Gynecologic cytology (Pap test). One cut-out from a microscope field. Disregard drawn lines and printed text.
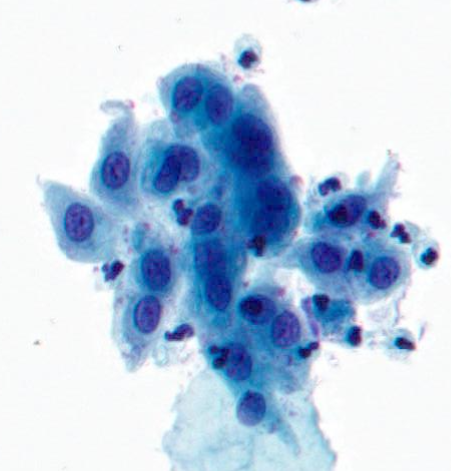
Read as atypical squamous cells, cannot exclude HSIL (ASC-H).